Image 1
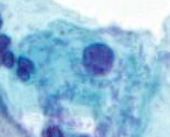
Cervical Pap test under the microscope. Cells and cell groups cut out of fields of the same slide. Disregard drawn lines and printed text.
Gardnerella vaginalis (shift in flora suggestive of bacterial vaginosis). Category: organism.
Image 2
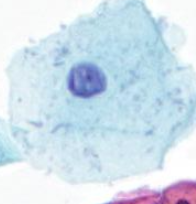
This shows Gardnerella vaginalis (shift in flora suggestive of bacterial vaginosis).
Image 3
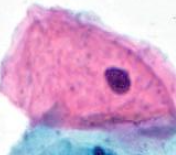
Read as superficial squamous cell(s).
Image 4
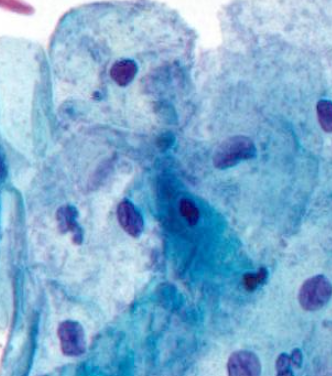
Gardnerella vaginalis (shift in flora suggestive of bacterial vaginosis). Category: organism.
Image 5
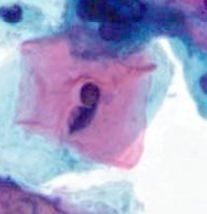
Seen here: superficial squamous cell(s) (category: normal cellular component).
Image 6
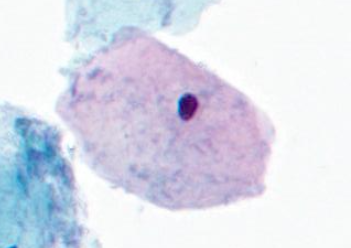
Superficial squamous cell(s). Category: normal cellular component.